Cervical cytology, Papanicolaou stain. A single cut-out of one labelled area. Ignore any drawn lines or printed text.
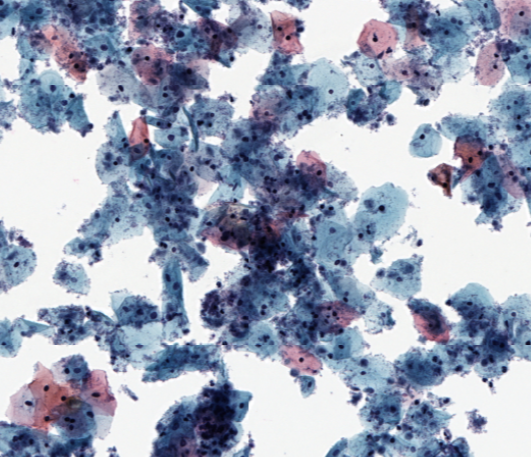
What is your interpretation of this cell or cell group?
Interpretation: Gardnerella vaginalis (shift in flora suggestive of bacterial vaginosis).